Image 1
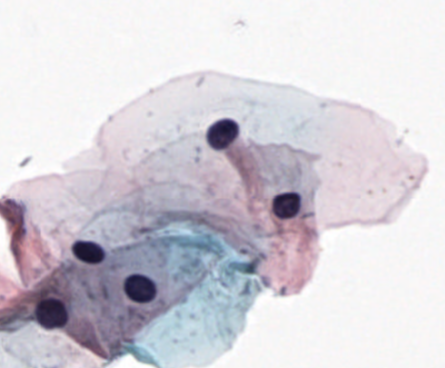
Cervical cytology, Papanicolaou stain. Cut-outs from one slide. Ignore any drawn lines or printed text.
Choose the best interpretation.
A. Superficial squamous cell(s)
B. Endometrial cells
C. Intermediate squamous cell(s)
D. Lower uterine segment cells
A. Superficial squamous cell(s)
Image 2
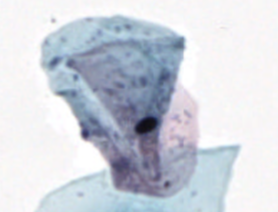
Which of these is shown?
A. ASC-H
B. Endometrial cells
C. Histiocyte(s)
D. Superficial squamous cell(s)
D. Superficial squamous cell(s)
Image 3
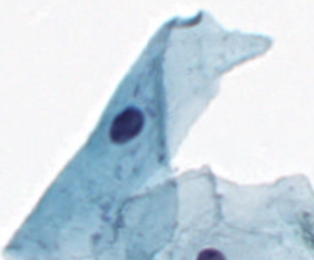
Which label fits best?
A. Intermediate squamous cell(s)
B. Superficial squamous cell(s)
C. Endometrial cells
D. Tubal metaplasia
A. Intermediate squamous cell(s)